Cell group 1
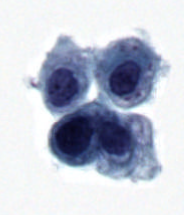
Papanicolaou-stained cervical cytology.
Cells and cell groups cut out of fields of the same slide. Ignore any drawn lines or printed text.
Seen here: HSIL (category: epithelial cell abnormality, squamous).
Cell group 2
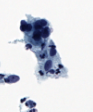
The finding here is ASC-H.